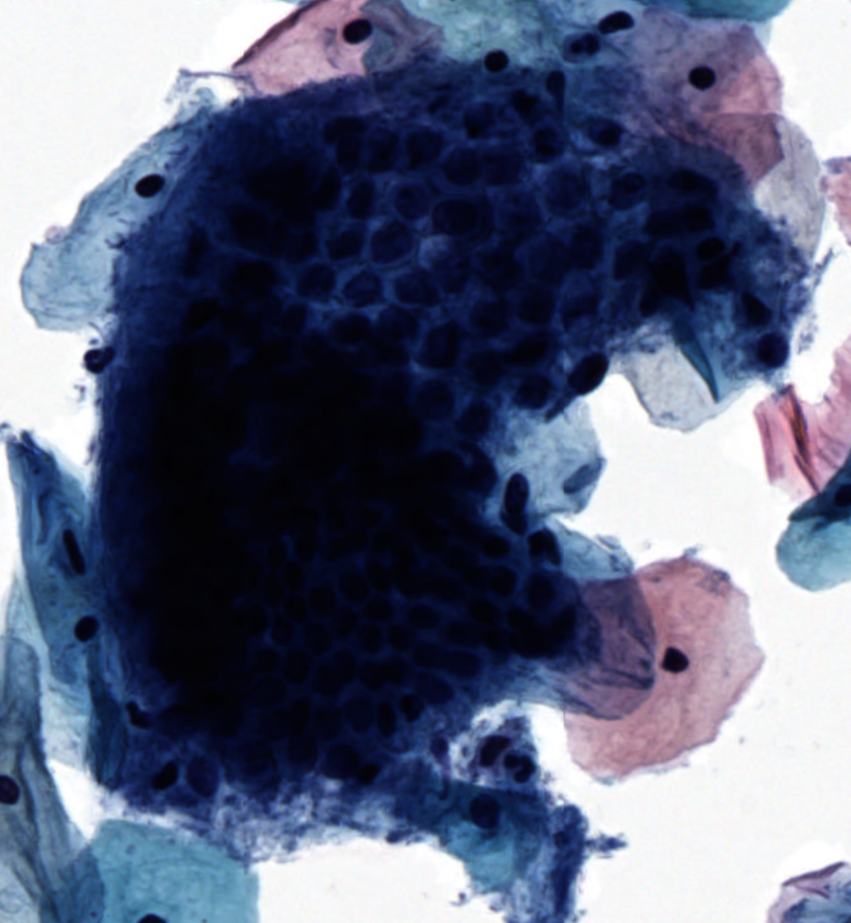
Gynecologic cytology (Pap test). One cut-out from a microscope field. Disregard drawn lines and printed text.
This shows endocervical cell(s).